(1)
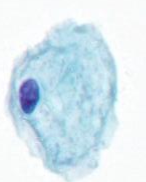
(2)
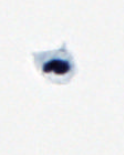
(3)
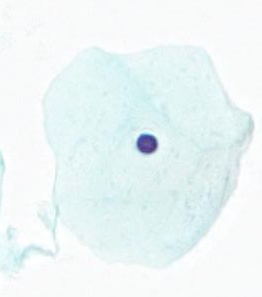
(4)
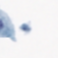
Gynecologic cytology (Pap test).
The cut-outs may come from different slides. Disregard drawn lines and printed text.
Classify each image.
Image 1: intermediate squamous cell(s)
Image 2: neutrophil(s)
Image 3: superficial squamous cell(s)
Image 4: Trichomonas vaginalis